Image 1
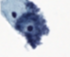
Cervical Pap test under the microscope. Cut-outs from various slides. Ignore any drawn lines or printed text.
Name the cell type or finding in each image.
Seen here: shift in flora suggestive of bacterial vaginosis (category: organism).
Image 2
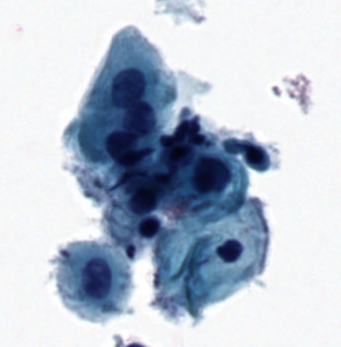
Squamous metaplasia. Category: non-neoplastic finding.
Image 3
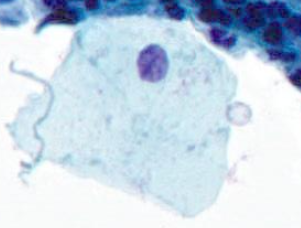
Interpretation: intermediate squamous cell(s).
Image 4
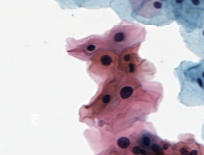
Atypical squamous cells of undetermined significance (ASC-US). Category: epithelial cell abnormality, squamous.
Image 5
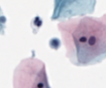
Trichomonas vaginalis. Category: organism.
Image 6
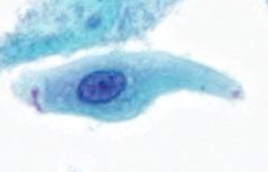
Squamous metaplasia.